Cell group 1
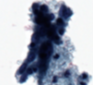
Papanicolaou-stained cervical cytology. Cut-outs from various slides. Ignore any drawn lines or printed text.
Finding: atypical endometrial cells, not otherwise specified
Category: epithelial cell abnormality, glandular
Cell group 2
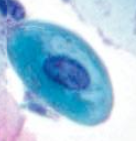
Finding: atypical squamous cells, cannot exclude HSIL (ASC-H)
Category: epithelial cell abnormality, squamous
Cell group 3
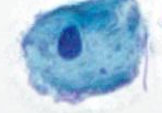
Finding: squamous metaplasia
Category: non-neoplastic finding
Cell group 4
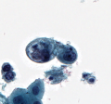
Finding: high-grade squamous intraepithelial lesion (HSIL)
Category: epithelial cell abnormality, squamous
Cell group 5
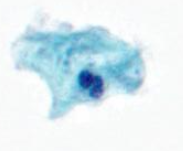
Finding: superficial squamous cell(s)
Category: normal cellular component
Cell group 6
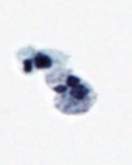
Finding: neutrophil(s)